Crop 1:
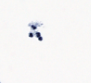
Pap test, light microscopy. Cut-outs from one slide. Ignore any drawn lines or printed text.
Interpretation: neutrophil(s).
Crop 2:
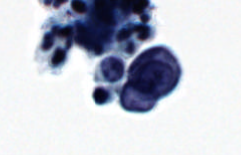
Read as high-grade squamous intraepithelial lesion (HSIL).
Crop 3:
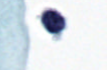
This shows lymphocyte(s).
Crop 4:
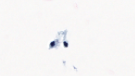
Neutrophil(s).
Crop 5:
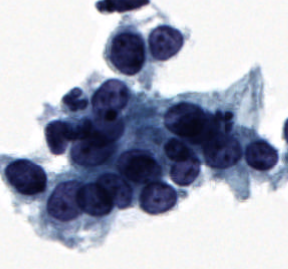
Atypical squamous cells, cannot exclude HSIL (ASC-H). Category: epithelial cell abnormality, squamous.